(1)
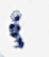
Gynecologic cytology (Pap test).
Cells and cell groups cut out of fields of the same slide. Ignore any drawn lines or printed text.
Interpretation: neutrophil(s).
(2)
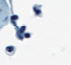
The finding here is neutrophil(s).
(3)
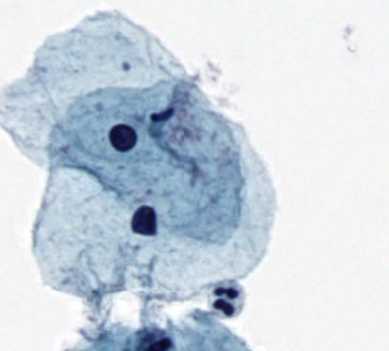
Seen here: superficial squamous cell(s) (category: normal cellular component).
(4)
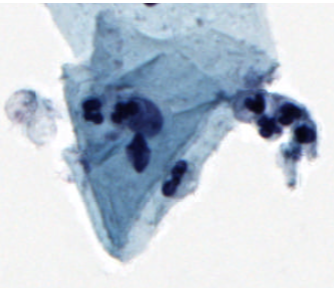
Intermediate squamous cell(s).